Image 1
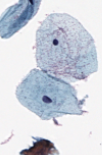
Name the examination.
Papanicolaou-stained cervical cytology.
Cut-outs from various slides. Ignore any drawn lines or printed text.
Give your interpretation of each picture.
This shows intermediate squamous cell(s).
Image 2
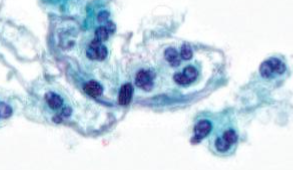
The finding here is neutrophil(s).
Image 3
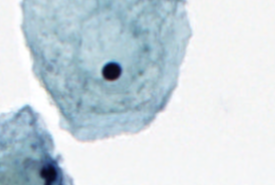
Read as superficial squamous cell(s).
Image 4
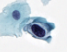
The finding here is low-grade squamous intraepithelial lesion (LSIL).
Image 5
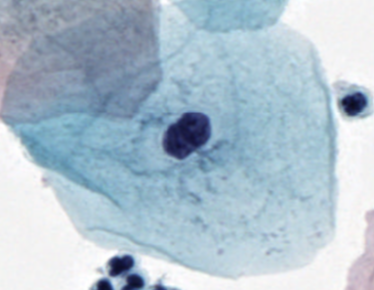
Interpretation: intermediate squamous cell(s).